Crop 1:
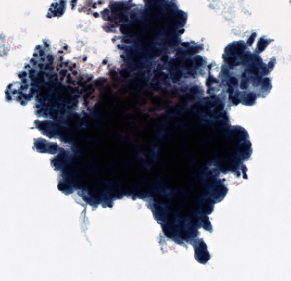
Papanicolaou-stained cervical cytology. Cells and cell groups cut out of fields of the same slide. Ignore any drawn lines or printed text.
Read as atypical glandular cells, favor neoplastic.
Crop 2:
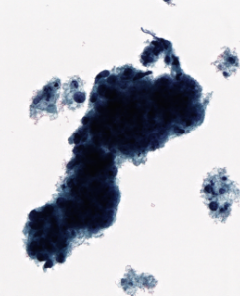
The finding here is atypical glandular cells, favor neoplastic.
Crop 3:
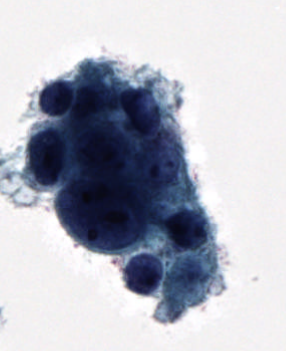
Interpretation: adenocarcinoma, not otherwise specified.
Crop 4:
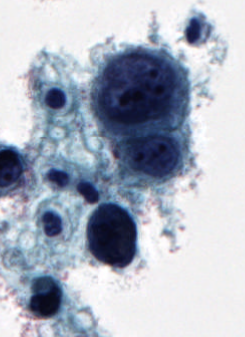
Seen here: adenocarcinoma, not otherwise specified (category: epithelial cell abnormality, glandular).
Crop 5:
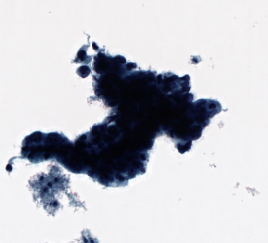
Seen here: atypical glandular cells, not otherwise specified (AGC-NOS) (category: epithelial cell abnormality, glandular).
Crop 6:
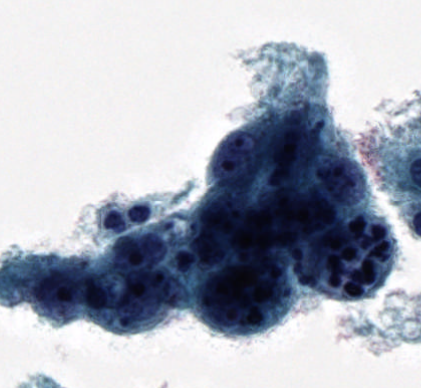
Interpretation: atypical endometrial cells, NOS.
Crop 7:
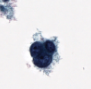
Atypical glandular cells, favor neoplastic.
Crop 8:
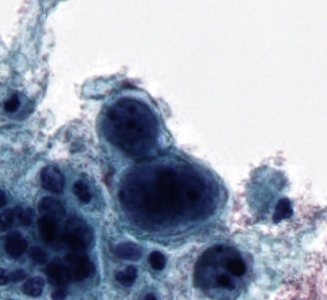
Read as adenocarcinoma, not otherwise specified.